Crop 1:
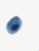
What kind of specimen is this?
Cervical cytology, Papanicolaou stain.
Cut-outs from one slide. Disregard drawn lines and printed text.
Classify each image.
Squamous metaplasia. Category: non-neoplastic finding.
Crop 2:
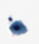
Seen here: squamous metaplasia (category: non-neoplastic finding).
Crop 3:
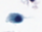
This shows squamous metaplasia.
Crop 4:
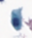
The finding here is squamous metaplasia.
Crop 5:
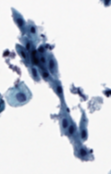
This shows squamous metaplasia.
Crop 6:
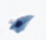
This shows squamous metaplasia.